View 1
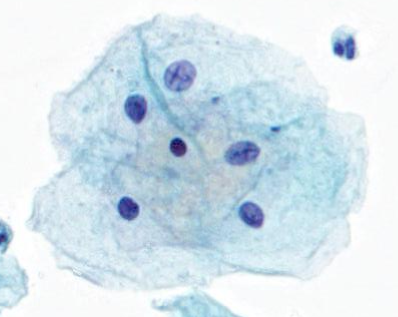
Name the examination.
Pap test, light microscopy.
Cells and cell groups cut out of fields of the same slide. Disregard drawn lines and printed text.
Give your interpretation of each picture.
This shows intermediate squamous cell(s).
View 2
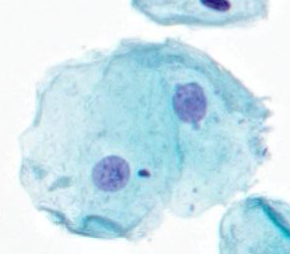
Read as intermediate squamous cell(s).
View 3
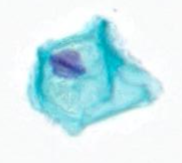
Intermediate squamous cell(s). Category: normal cellular component.
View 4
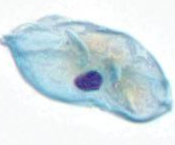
Intermediate squamous cell(s).
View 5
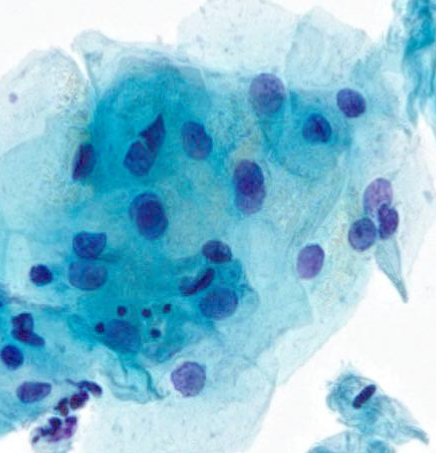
Interpretation: intermediate squamous cell(s).
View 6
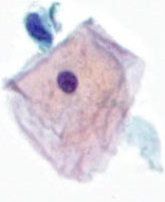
Superficial squamous cell(s).
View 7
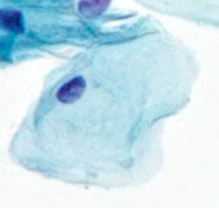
Read as intermediate squamous cell(s).
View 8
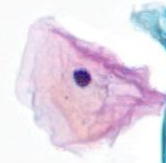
Superficial squamous cell(s). Category: normal cellular component.